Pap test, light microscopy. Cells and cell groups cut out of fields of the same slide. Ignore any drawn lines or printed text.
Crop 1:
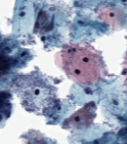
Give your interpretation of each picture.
The finding here is Gardnerella vaginalis (shift in flora suggestive of bacterial vaginosis).
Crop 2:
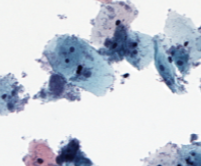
The finding here is Gardnerella vaginalis (shift in flora suggestive of bacterial vaginosis).
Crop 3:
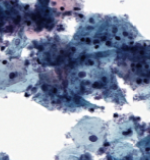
Gardnerella vaginalis (shift in flora suggestive of bacterial vaginosis).
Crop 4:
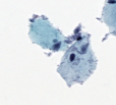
Gardnerella vaginalis (shift in flora suggestive of bacterial vaginosis).
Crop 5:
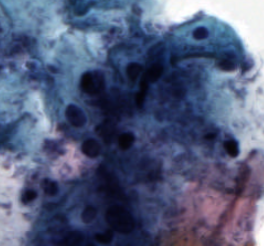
Interpretation: Gardnerella vaginalis (shift in flora suggestive of bacterial vaginosis).
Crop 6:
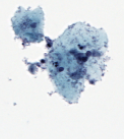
This shows Gardnerella vaginalis (shift in flora suggestive of bacterial vaginosis).